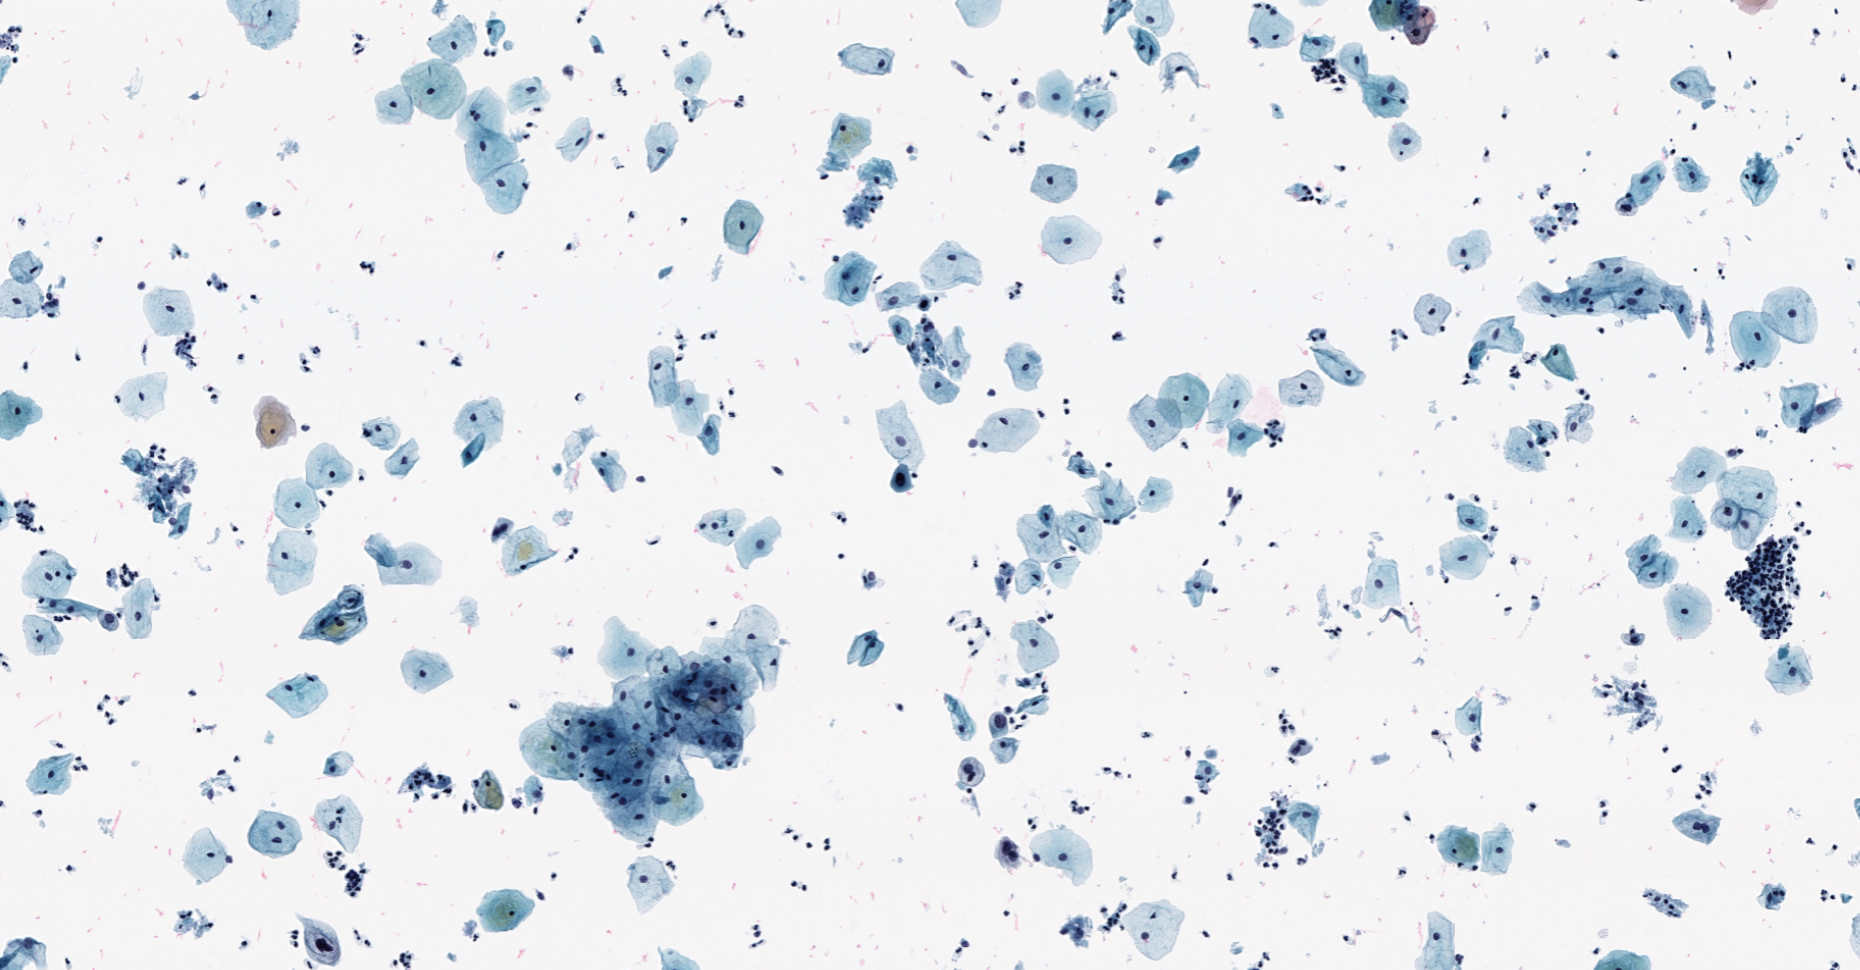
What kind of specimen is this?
Papanicolaou-stained cervical cytology.
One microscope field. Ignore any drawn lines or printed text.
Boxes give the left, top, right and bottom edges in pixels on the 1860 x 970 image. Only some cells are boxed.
- left=859, top=445, right=946, bottom=534: atypical squamous cells, cannot exclude HSIL (ASC-H)